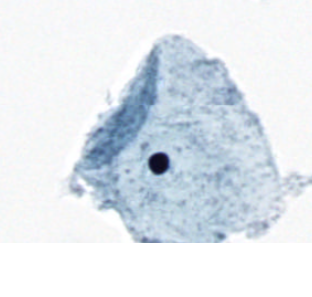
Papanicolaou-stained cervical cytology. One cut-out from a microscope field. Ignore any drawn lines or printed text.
Finding: superficial squamous cell(s)
Category: normal cellular component